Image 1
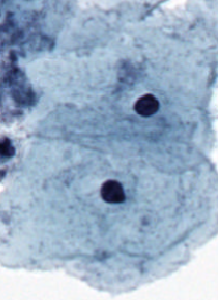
Cervical Pap test under the microscope.
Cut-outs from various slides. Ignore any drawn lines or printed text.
Seen here: superficial squamous cell(s) (category: normal cellular component).
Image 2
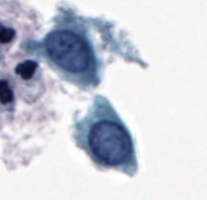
The finding here is parabasal cell(s).
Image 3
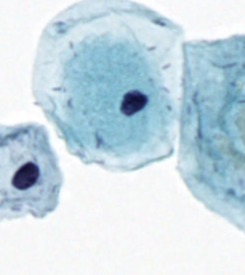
Superficial squamous cell(s).
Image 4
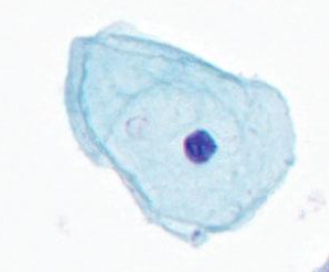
The finding here is intermediate squamous cell(s).
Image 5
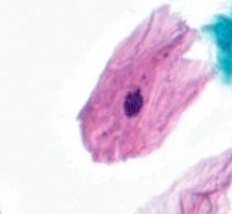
Read as superficial squamous cell(s).